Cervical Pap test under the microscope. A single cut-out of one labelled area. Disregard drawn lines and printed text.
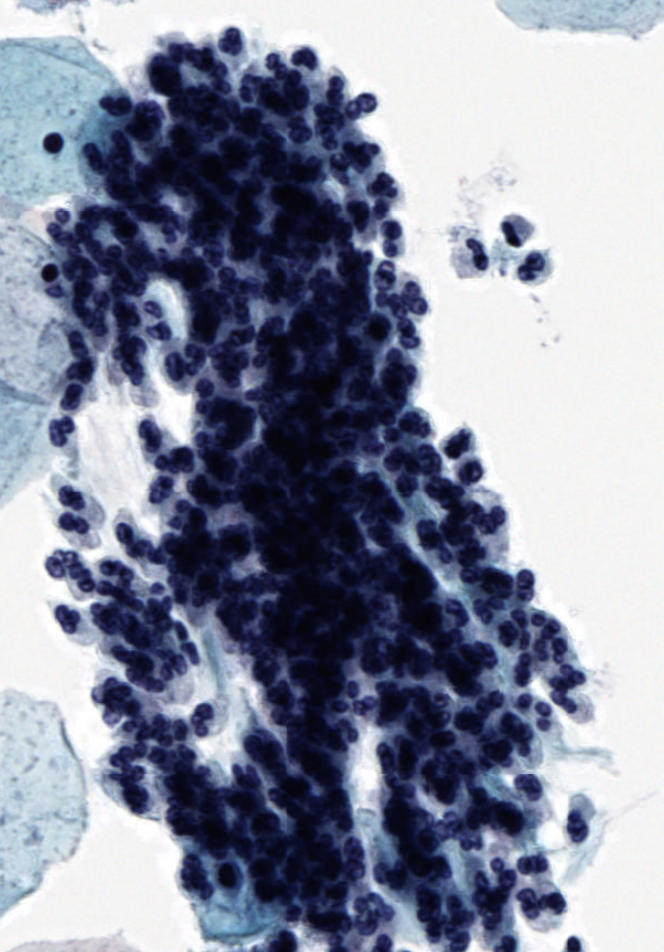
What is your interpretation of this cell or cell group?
The finding here is neutrophil(s).